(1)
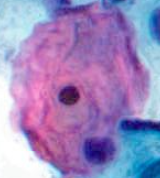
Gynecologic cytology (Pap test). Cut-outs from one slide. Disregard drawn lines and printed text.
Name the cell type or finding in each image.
This shows superficial squamous cell(s).
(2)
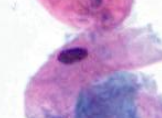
Interpretation: superficial squamous cell(s).
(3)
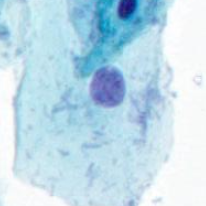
Read as Gardnerella vaginalis (shift in flora suggestive of bacterial vaginosis).
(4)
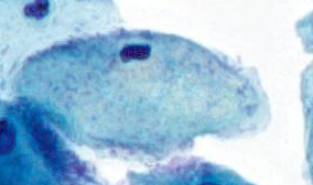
The finding here is Gardnerella vaginalis (shift in flora suggestive of bacterial vaginosis).
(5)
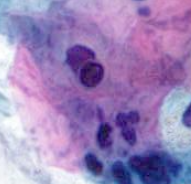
Read as superficial squamous cell(s).